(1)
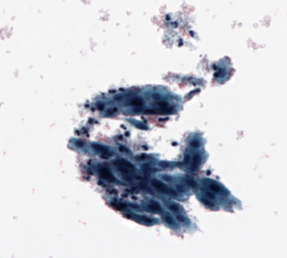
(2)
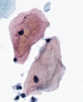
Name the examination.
Pap test, light microscopy.
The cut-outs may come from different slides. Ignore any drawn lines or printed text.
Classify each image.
Image 1: parabasal cell(s)
Image 2: superficial squamous cell(s)